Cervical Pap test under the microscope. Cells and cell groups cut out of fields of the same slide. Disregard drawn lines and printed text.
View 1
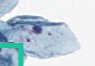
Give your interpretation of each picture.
Read as intermediate squamous cell(s).
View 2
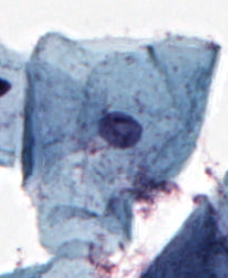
Seen here: intermediate squamous cell(s) (category: normal cellular component).
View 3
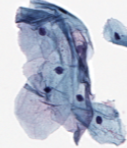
The finding here is intermediate squamous cell(s).
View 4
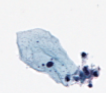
The finding here is intermediate squamous cell(s).